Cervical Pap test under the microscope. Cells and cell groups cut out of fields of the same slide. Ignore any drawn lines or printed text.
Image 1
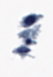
Endocervical glandular cell(s).
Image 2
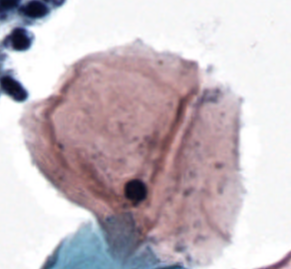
Read as superficial squamous cell(s).
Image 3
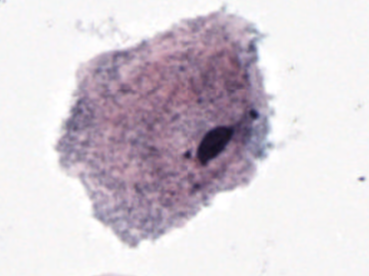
Gardnerella vaginalis. Category: organism.